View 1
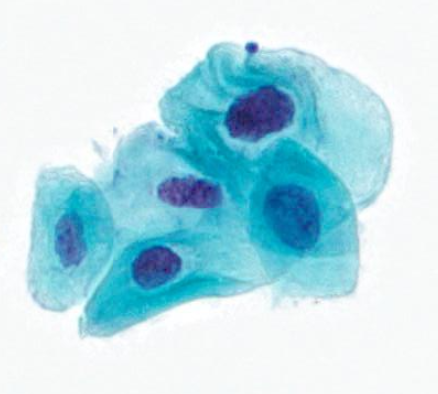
Papanicolaou-stained cervical cytology.
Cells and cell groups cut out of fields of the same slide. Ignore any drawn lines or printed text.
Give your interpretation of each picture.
The finding here is LSIL.
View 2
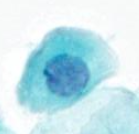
ASC-H. Category: epithelial cell abnormality, squamous.
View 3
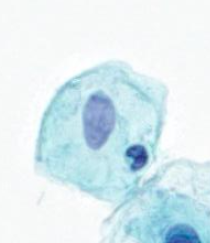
Read as intermediate squamous cell(s).
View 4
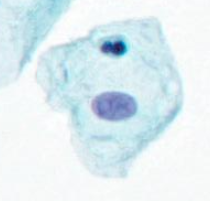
The finding here is intermediate squamous cell(s).
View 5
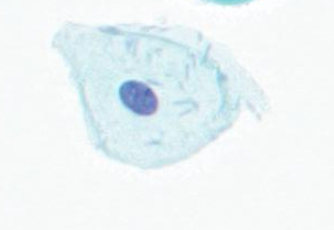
Intermediate squamous cell(s). Category: normal cellular component.
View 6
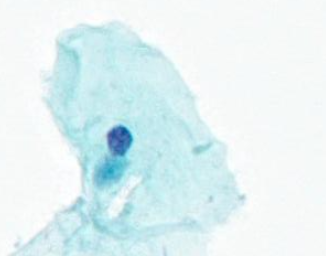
The finding here is superficial squamous cell(s).
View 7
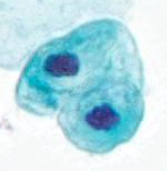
The finding here is atypical squamous cells of undetermined significance (ASC-US).
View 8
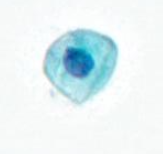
Interpretation: squamous metaplasia.